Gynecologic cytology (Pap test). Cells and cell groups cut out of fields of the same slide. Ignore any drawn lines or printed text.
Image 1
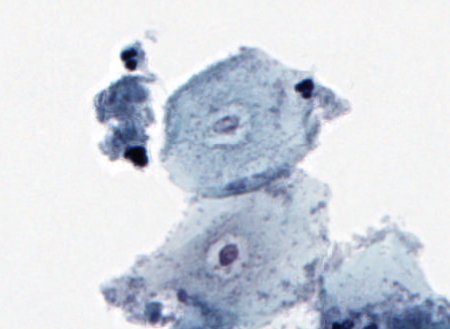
This shows squamous cell(s) with a perinuclear halo.
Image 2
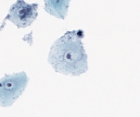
The finding here is squamous cell(s) with a perinuclear halo.
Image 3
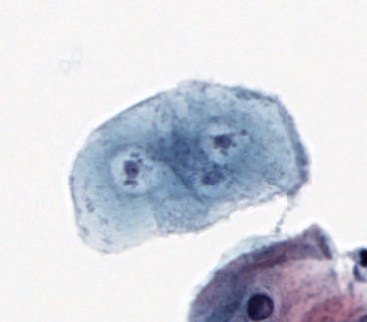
Read as squamous cell(s) with a perinuclear halo.
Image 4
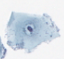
Read as squamous cell(s) with a perinuclear halo.
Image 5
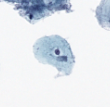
Read as squamous cell(s) with a perinuclear halo.
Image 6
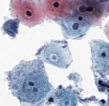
This shows squamous cell(s) with a perinuclear halo.